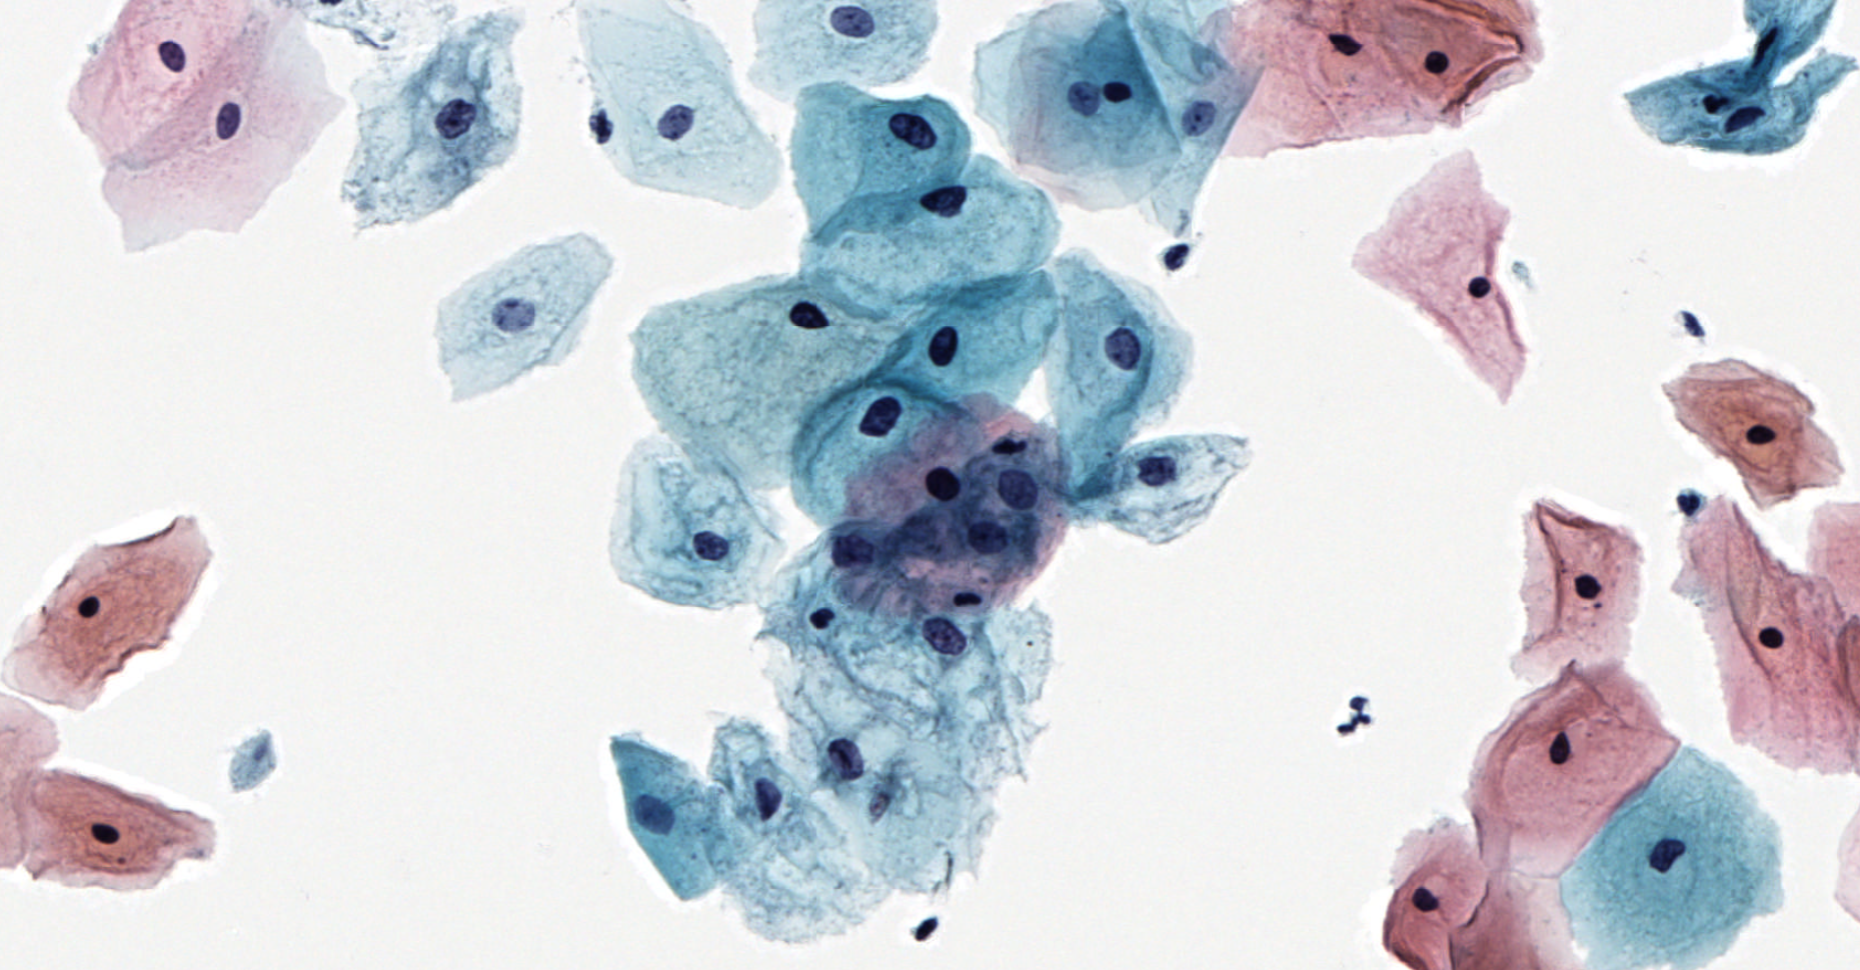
Cervical Pap test under the microscope.
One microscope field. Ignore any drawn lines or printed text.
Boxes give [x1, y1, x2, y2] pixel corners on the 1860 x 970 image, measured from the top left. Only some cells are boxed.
1. Intermediate squamous cell(s): [584, 221, 1294, 891]